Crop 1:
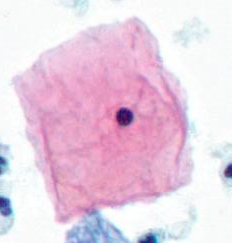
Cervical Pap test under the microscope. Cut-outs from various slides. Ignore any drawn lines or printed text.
Interpretation: superficial squamous cell(s).
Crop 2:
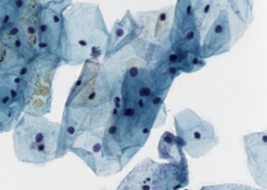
Seen here: intermediate squamous cell(s) (category: normal cellular component).
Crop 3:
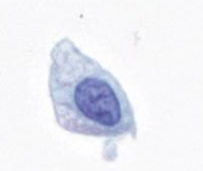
This shows LSIL.
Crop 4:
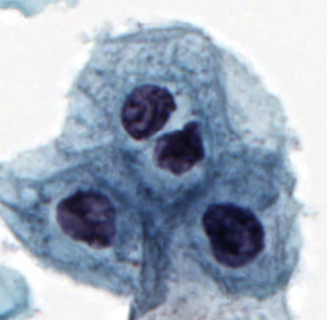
The finding here is LSIL.
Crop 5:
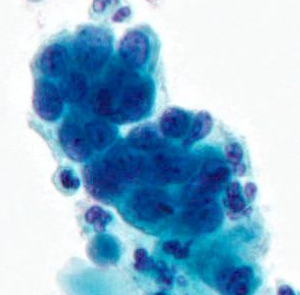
Interpretation: endocervical glandular cell(s).
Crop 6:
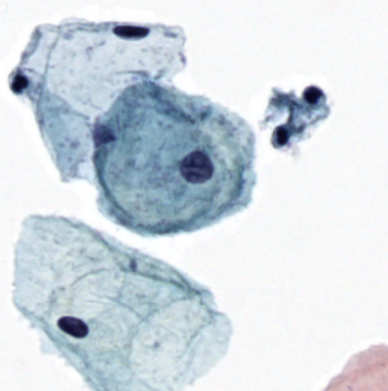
Read as intermediate squamous cell(s).
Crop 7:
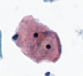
This shows superficial squamous cell(s).
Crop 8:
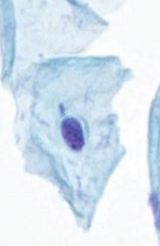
Interpretation: ASC-US.